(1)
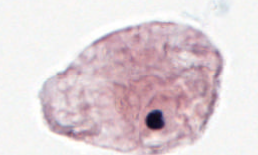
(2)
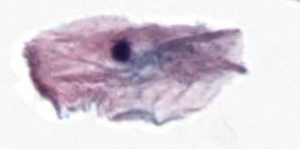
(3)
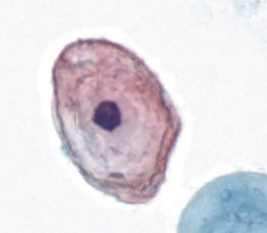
Pap test, light microscopy.
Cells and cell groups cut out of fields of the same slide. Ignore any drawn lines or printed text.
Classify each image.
Image 1: superficial squamous cell(s)
Image 2: superficial squamous cell(s)
Image 3: intermediate squamous cell(s)